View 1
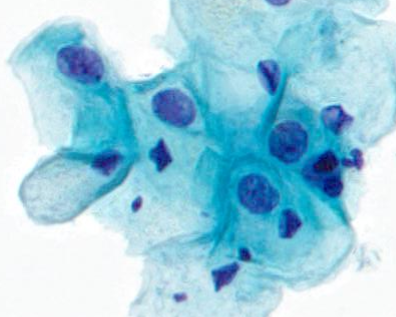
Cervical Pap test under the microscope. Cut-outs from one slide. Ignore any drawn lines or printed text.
The finding here is atypical squamous cells of undetermined significance (ASC-US).
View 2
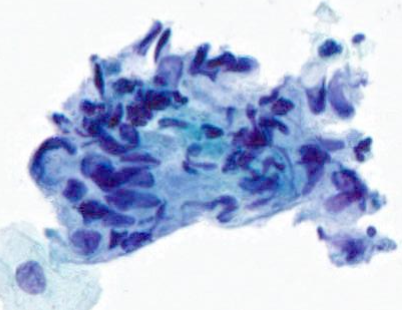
Interpretation: atypical endocervical cells, NOS.
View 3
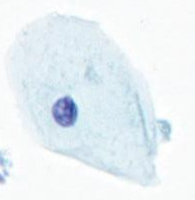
Interpretation: intermediate squamous cell(s).
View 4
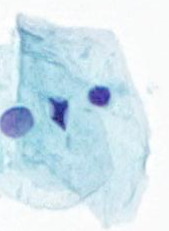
Intermediate squamous cell(s).